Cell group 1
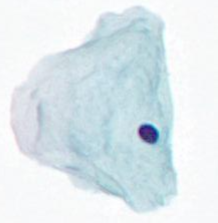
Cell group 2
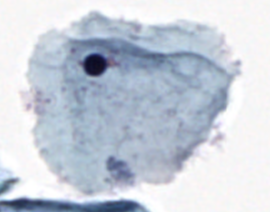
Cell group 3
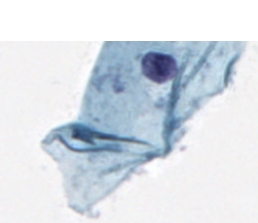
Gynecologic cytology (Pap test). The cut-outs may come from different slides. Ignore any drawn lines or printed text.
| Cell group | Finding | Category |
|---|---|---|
| 1 | superficial squamous cell(s) | normal cellular component |
| 2 | superficial squamous cell(s) | normal cellular component |
| 3 | intermediate squamous cell(s) | normal cellular component |